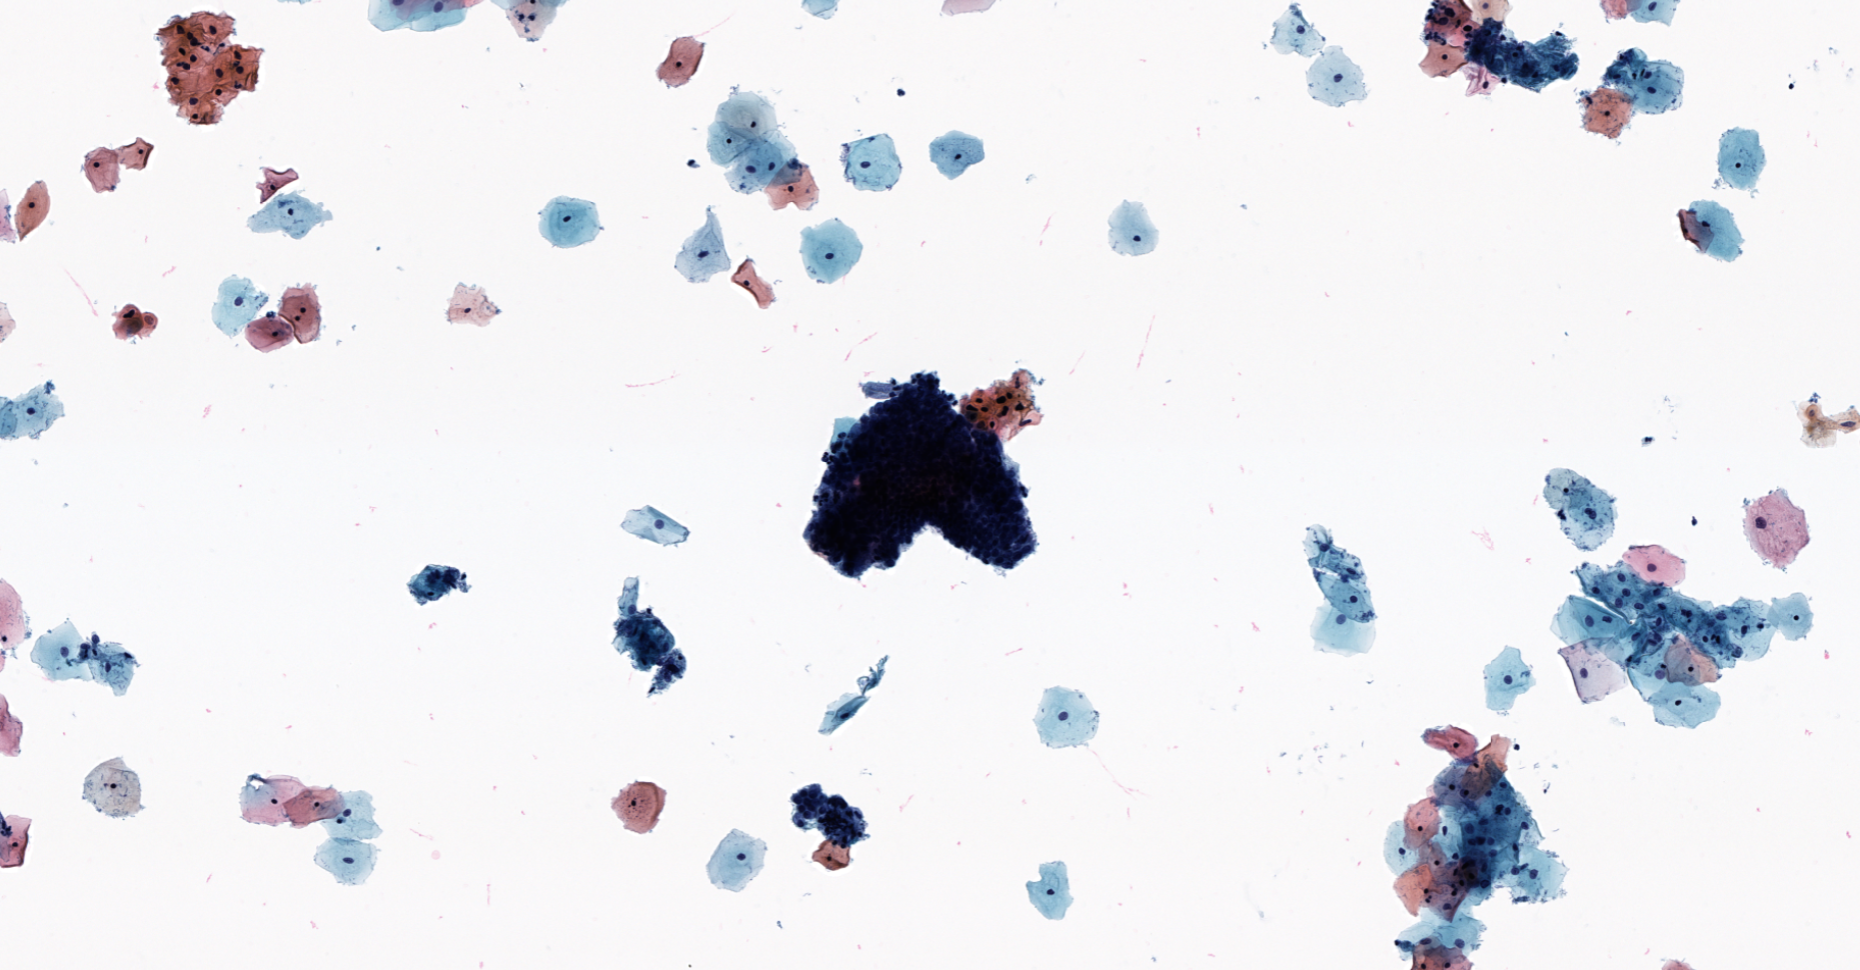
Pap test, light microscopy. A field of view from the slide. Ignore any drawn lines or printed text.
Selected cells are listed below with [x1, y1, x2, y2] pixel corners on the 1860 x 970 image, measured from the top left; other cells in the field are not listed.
- [743, 318, 1125, 608]: endocervical cell(s)